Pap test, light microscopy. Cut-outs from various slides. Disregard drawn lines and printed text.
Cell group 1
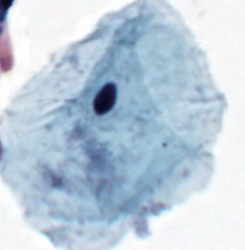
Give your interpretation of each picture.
Read as superficial squamous cell(s).
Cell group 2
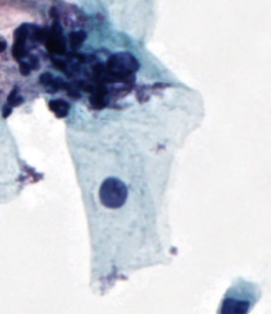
This shows intermediate squamous cell(s).
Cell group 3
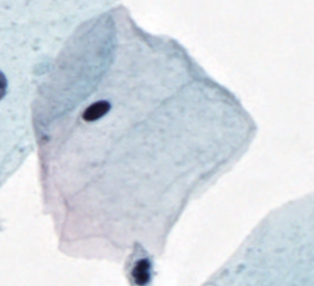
The finding here is superficial squamous cell(s).
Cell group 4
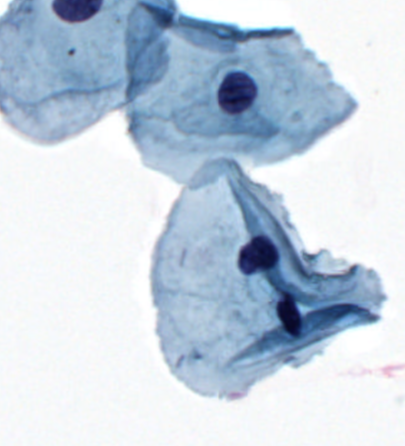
The finding here is intermediate squamous cell(s).
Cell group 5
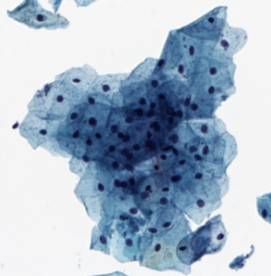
The finding here is intermediate squamous cell(s).
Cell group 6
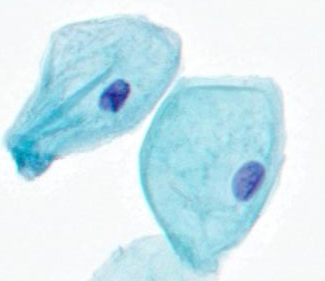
Intermediate squamous cell(s). Category: normal cellular component.
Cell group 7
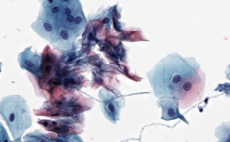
Interpretation: fungal organisms morphologically consistent with Candida spp.
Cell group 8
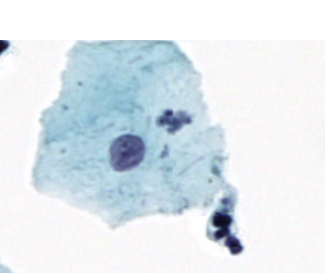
This shows intermediate squamous cell(s).